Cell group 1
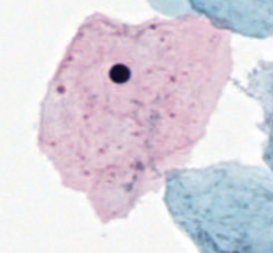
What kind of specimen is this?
Cervical Pap test under the microscope.
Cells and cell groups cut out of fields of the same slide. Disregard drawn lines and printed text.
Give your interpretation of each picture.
Seen here: superficial squamous cell(s) (category: normal cellular component).
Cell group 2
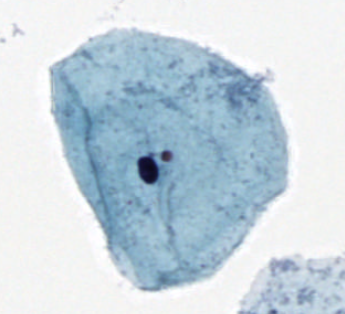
Interpretation: superficial squamous cell(s).
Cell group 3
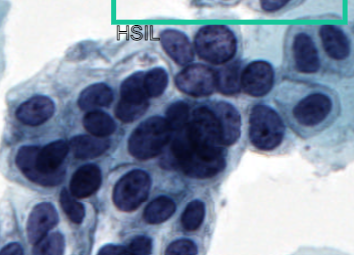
The finding here is HSIL.
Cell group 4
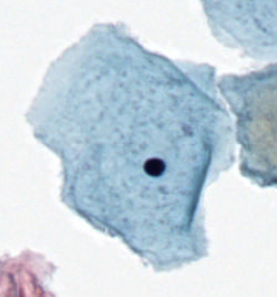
Superficial squamous cell(s).
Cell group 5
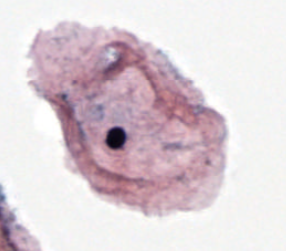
Superficial squamous cell(s).
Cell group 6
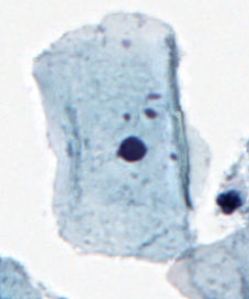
Superficial squamous cell(s). Category: normal cellular component.